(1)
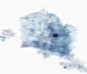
Cervical cytology, Papanicolaou stain.
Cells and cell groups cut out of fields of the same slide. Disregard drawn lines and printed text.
Shift in flora suggestive of bacterial vaginosis. Category: organism.
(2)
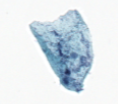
Interpretation: shift in flora suggestive of bacterial vaginosis.
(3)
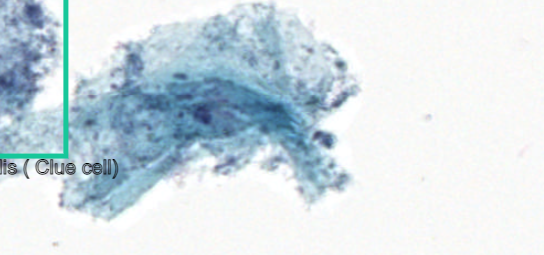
Seen here: shift in flora suggestive of bacterial vaginosis (category: organism).